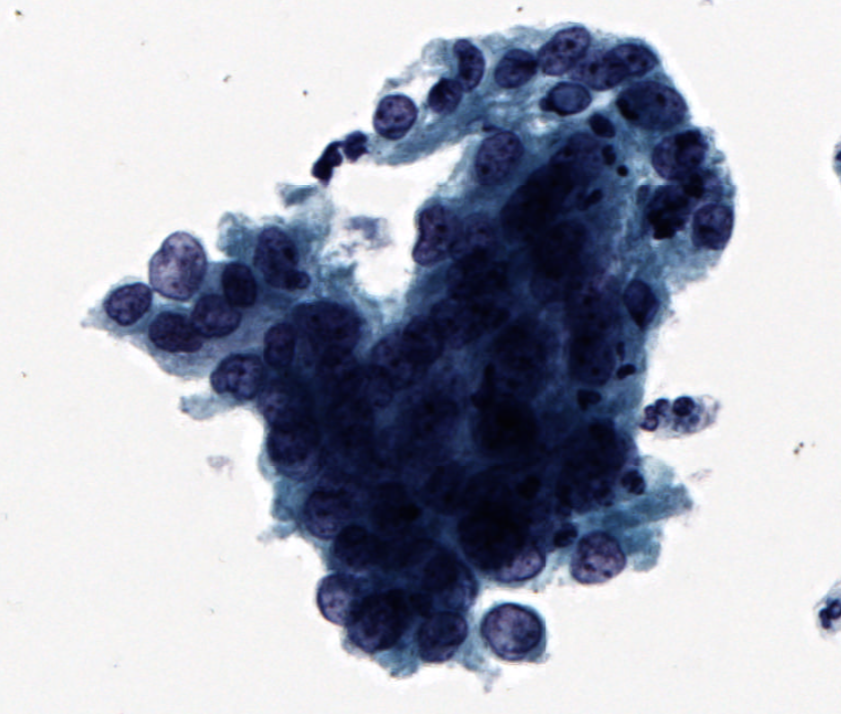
Cervical Pap test under the microscope.
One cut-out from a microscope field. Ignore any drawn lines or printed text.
Finding: HSIL
Category: epithelial cell abnormality, squamous